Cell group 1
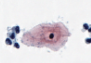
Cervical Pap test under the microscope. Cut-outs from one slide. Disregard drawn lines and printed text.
{"finding": "squamous cell(s) with a perinuclear halo"}
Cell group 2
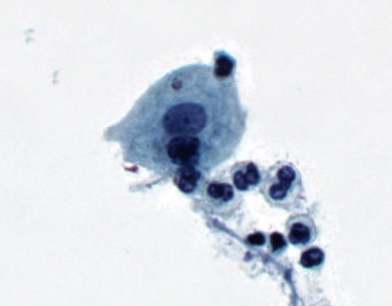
{"finding": "squamous metaplasia", "category": "non-neoplastic finding"}
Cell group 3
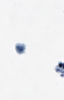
{"finding": "Trichomonas vaginalis", "category": "organism"}
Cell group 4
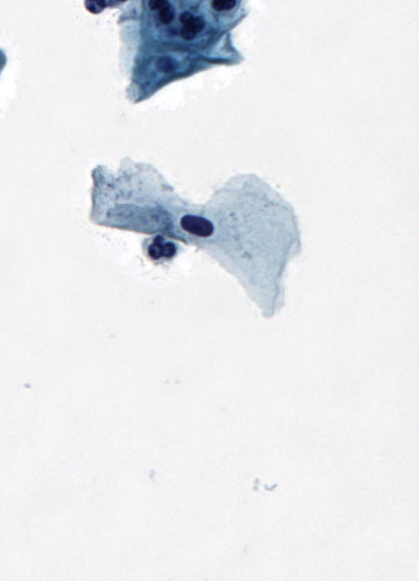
{"finding": "intermediate squamous cell(s)", "category": "normal cellular component"}